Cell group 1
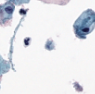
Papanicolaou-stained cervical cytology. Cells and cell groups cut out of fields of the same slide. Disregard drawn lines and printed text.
Finding: Trichomonas vaginalis
Category: organism
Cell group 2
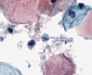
Finding: Trichomonas vaginalis
Category: organism
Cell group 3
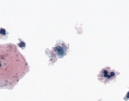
Finding: Trichomonas vaginalis
Category: organism
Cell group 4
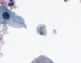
Finding: Trichomonas vaginalis
Category: organism
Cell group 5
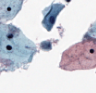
Finding: Trichomonas vaginalis
Category: organism